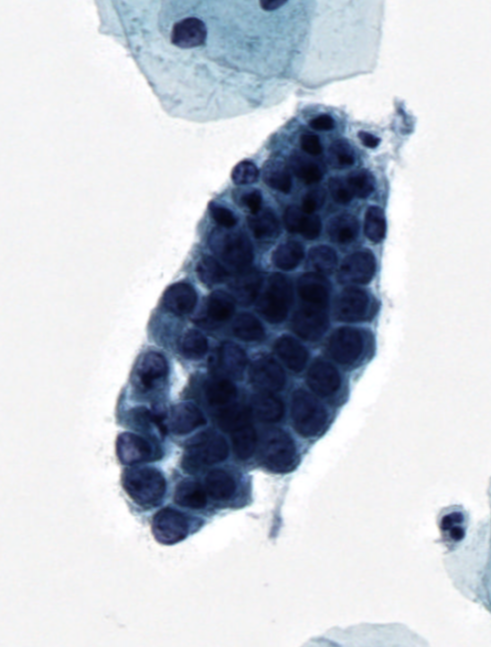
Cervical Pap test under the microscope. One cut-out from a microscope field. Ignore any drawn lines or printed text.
This shows endocervical glandular cell(s).